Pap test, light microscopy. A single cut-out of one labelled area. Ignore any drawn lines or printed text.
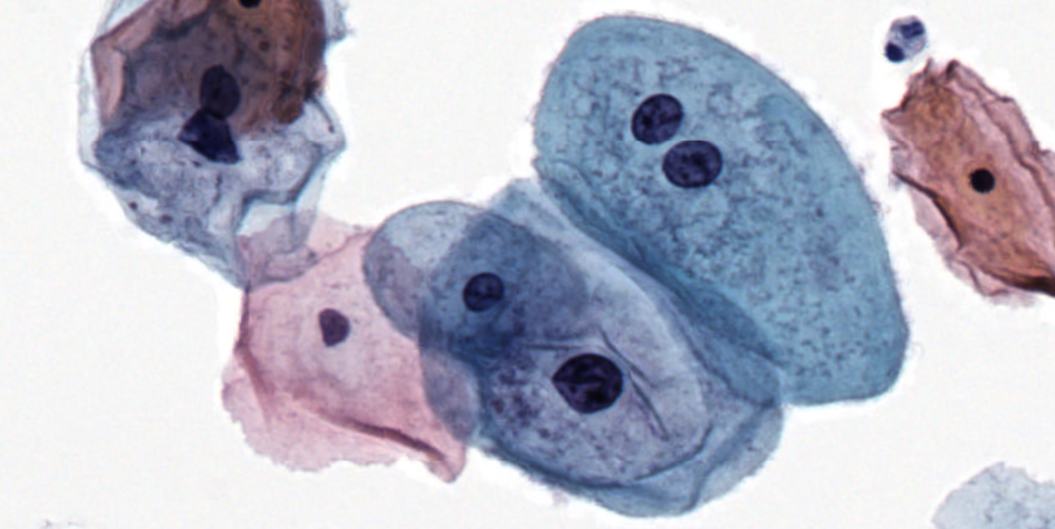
The finding here is ASC-US.